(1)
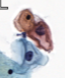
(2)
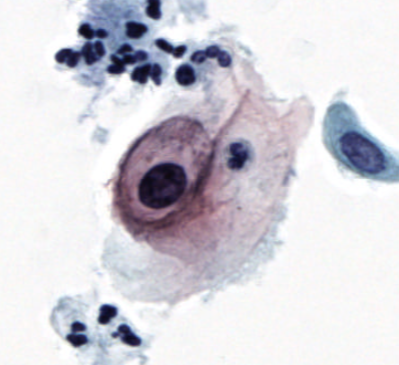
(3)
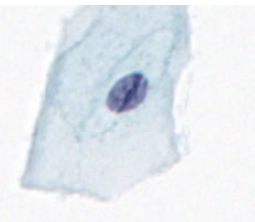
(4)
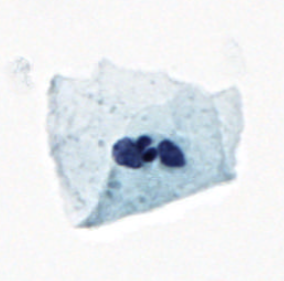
Cervical Pap test under the microscope.
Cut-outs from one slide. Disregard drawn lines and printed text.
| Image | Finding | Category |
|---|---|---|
| 1 | LSIL | epithelial cell abnormality, squamous |
| 2 | LSIL | epithelial cell abnormality, squamous |
| 3 | intermediate squamous cell(s) | normal cellular component |
| 4 | intermediate squamous cell(s) | normal cellular component |